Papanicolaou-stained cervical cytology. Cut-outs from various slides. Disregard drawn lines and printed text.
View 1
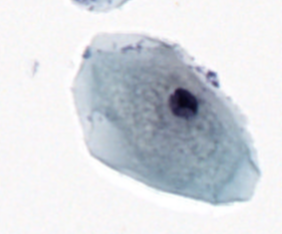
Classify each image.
Seen here: superficial squamous cell(s) (category: normal cellular component).
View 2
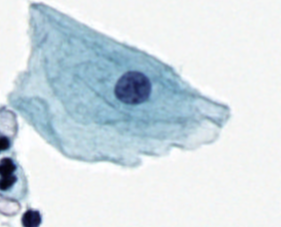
The finding here is intermediate squamous cell(s).
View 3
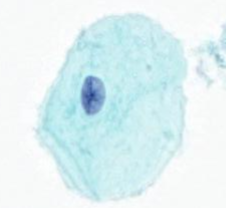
The finding here is intermediate squamous cell(s).
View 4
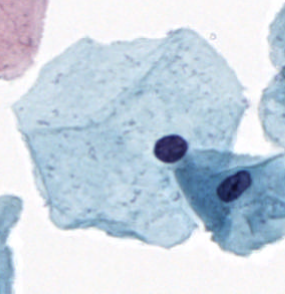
The finding here is intermediate squamous cell(s).
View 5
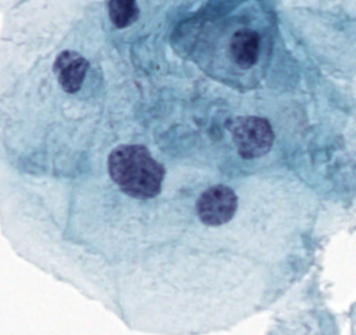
Seen here: intermediate squamous cell(s) (category: normal cellular component).